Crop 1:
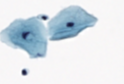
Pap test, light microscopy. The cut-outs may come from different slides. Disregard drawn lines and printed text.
Finding: intermediate squamous cell(s)
Category: normal cellular component
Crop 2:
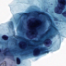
Finding: low-grade squamous intraepithelial lesion (LSIL)
Category: epithelial cell abnormality, squamous
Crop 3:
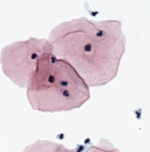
Finding: superficial squamous cell(s)
Category: normal cellular component